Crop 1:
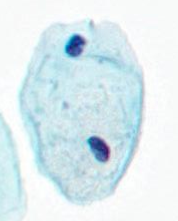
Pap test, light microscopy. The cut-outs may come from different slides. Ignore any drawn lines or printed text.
Finding: intermediate squamous cell(s)
Category: normal cellular component
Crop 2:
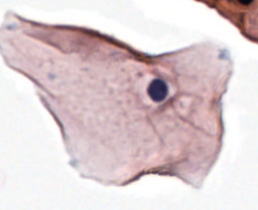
Finding: superficial squamous cell(s)
Category: normal cellular component
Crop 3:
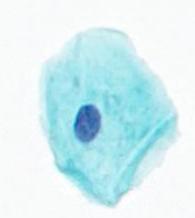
Finding: intermediate squamous cell(s)
Category: normal cellular component
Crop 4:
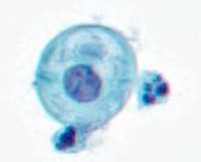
Finding: squamous metaplasia
Category: non-neoplastic finding
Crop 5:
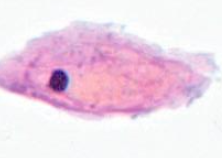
Finding: superficial squamous cell(s)
Category: normal cellular component
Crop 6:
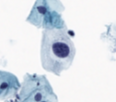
Finding: low-grade squamous intraepithelial lesion (LSIL)
Category: epithelial cell abnormality, squamous